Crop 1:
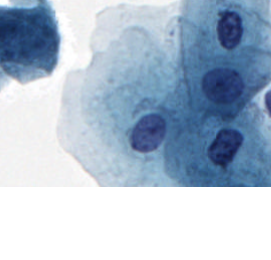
Gynecologic cytology (Pap test).
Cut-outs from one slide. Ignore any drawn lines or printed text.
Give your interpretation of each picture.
Read as intermediate squamous cell(s).
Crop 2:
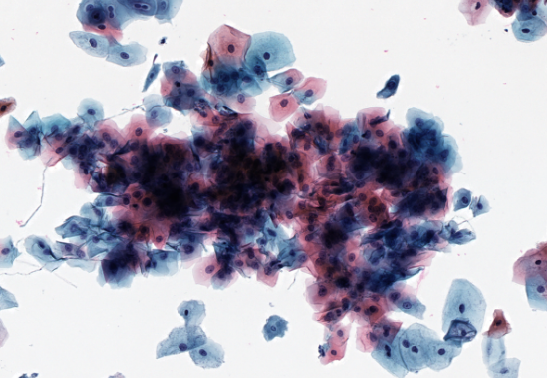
Seen here: fungal organisms morphologically consistent with Candida spp. (category: organism).
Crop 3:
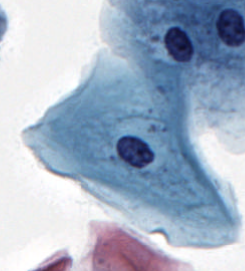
The finding here is intermediate squamous cell(s).
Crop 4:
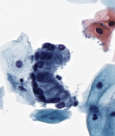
Endocervical cell(s).
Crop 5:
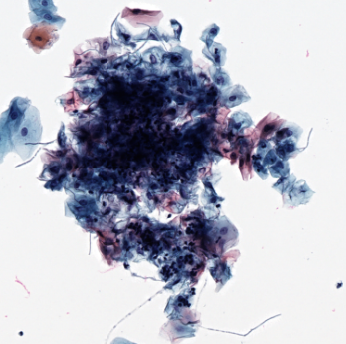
Read as fungal organisms morphologically consistent with Candida spp.
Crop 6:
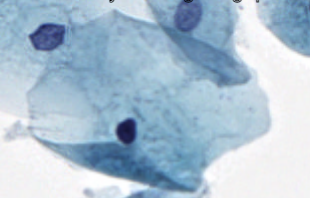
This shows superficial squamous cell(s).